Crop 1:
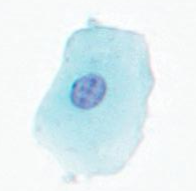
Gynecologic cytology (Pap test).
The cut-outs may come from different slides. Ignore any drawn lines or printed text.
This shows intermediate squamous cell(s).
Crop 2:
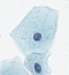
The finding here is intermediate squamous cell(s).
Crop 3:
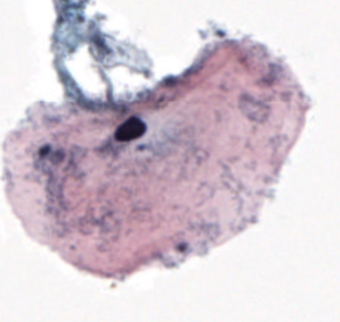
Gardnerella vaginalis (shift in flora suggestive of bacterial vaginosis). Category: organism.